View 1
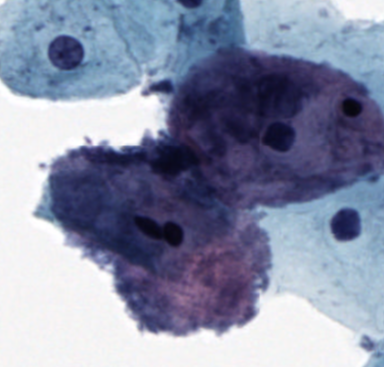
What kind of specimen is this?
Papanicolaou-stained cervical cytology.
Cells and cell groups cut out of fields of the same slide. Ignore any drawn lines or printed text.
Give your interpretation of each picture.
The finding here is Gardnerella vaginalis.
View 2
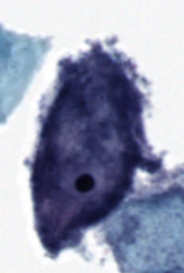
Read as Gardnerella vaginalis.